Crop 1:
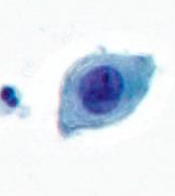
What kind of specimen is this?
Papanicolaou-stained cervical cytology.
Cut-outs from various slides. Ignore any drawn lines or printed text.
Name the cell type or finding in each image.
HSIL.
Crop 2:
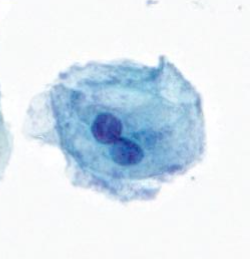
The finding here is Gardnerella vaginalis (shift in flora suggestive of bacterial vaginosis).
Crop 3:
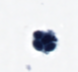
The finding here is endocervical cell(s).
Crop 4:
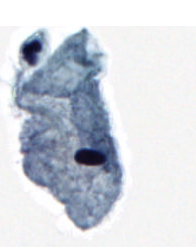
Seen here: superficial squamous cell(s) (category: normal cellular component).